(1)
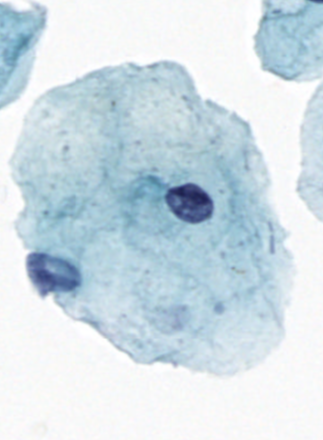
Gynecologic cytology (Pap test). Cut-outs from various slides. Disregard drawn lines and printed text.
The finding here is intermediate squamous cell(s).
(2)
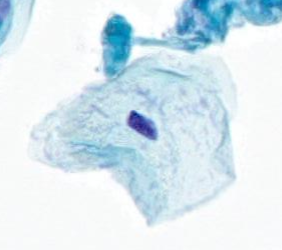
ASC-US. Category: epithelial cell abnormality, squamous.